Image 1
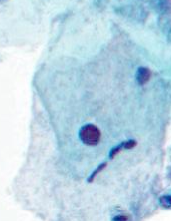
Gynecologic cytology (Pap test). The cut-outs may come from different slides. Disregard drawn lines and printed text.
Interpretation: superficial squamous cell(s).
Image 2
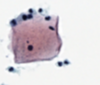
Superficial squamous cell(s).
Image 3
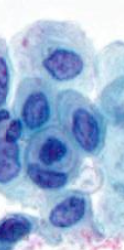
This shows high-grade squamous intraepithelial lesion (HSIL).
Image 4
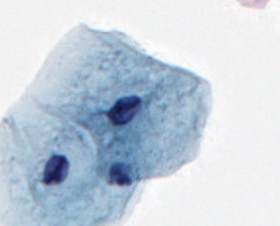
Intermediate squamous cell(s).